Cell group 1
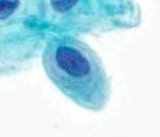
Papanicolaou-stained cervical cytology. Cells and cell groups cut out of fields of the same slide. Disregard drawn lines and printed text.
Interpretation: LSIL.
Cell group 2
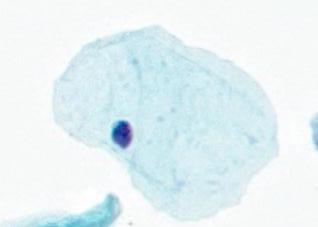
Seen here: superficial squamous cell(s) (category: normal cellular component).
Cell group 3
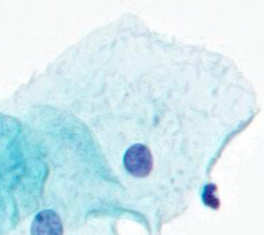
Interpretation: intermediate squamous cell(s).
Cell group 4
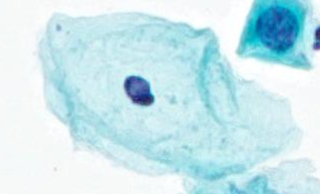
Atypical squamous cells of undetermined significance (ASC-US).
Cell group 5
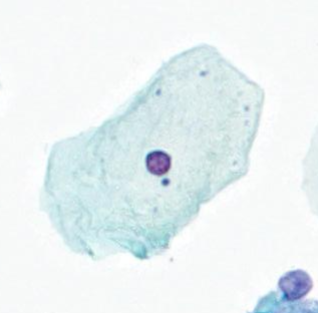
This shows superficial squamous cell(s).
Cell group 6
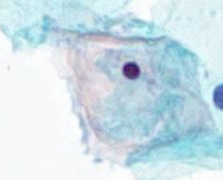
Superficial squamous cell(s). Category: normal cellular component.